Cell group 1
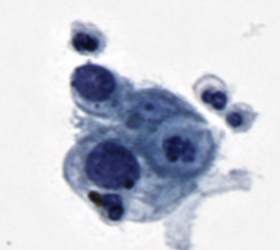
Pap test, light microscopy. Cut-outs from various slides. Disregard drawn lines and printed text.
The finding here is HSIL.
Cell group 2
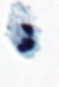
Polymorphonuclear neutrophil(s).
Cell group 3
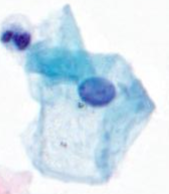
This shows intermediate squamous cell(s).
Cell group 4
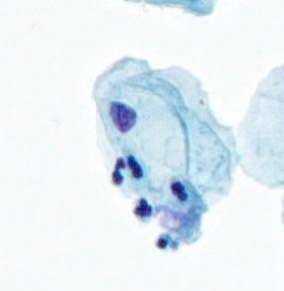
This shows intermediate squamous cell(s).
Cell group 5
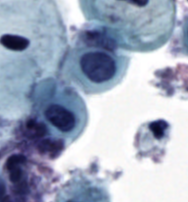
Seen here: ASC-H (category: epithelial cell abnormality, squamous).